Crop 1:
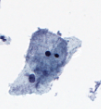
Gynecologic cytology (Pap test).
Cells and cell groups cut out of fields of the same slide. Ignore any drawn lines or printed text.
This shows shift in flora suggestive of bacterial vaginosis.
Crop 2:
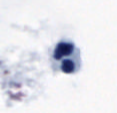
Interpretation: neutrophil(s).
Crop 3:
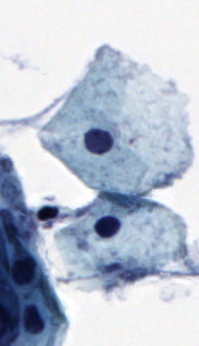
This shows parabasal cell(s).